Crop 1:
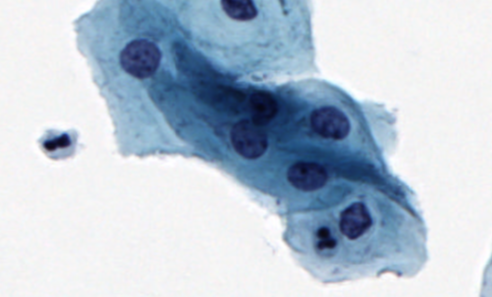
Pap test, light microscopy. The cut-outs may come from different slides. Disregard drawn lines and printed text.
Interpretation: intermediate squamous cell(s).
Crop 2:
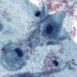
Read as squamous metaplasia.